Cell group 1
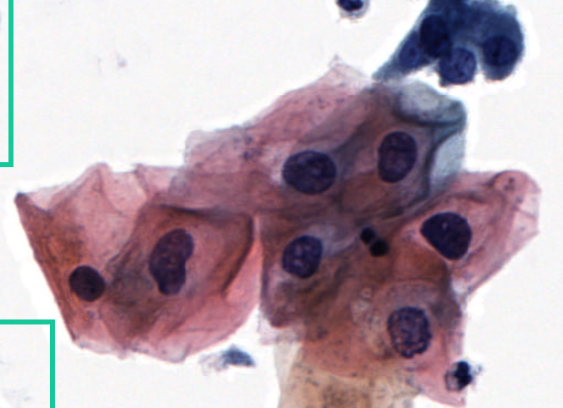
Gynecologic cytology (Pap test).
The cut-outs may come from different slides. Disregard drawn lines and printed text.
Finding: LSIL
Category: epithelial cell abnormality, squamous
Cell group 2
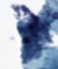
Finding: Gardnerella vaginalis
Category: organism
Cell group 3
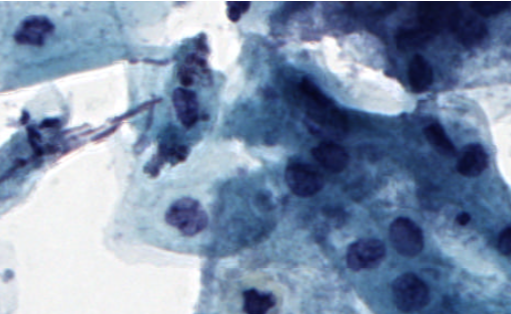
Finding: Candida spp.
Category: organism
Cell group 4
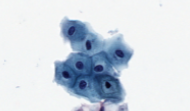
Finding: intermediate squamous cell(s)
Category: normal cellular component
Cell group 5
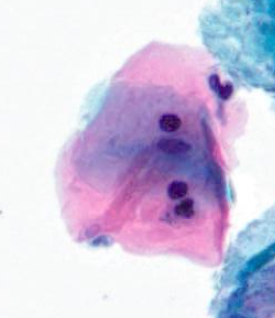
Finding: superficial squamous cell(s)
Category: normal cellular component